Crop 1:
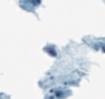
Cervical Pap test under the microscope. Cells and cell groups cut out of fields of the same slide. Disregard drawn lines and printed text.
{"finding": "Trichomonas vaginalis", "category": "organism"}
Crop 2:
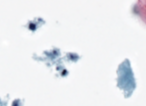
{"finding": "Trichomonas vaginalis", "category": "organism"}
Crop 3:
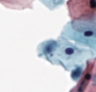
{"finding": "Trichomonas vaginalis", "category": "organism"}
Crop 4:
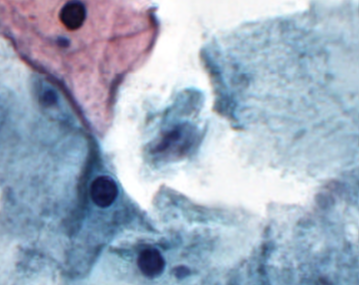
{"finding": "Trichomonas vaginalis", "category": "organism"}
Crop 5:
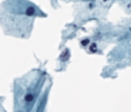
{"finding": "Trichomonas vaginalis", "category": "organism"}
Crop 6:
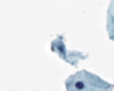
{"finding": "Trichomonas vaginalis", "category": "organism"}
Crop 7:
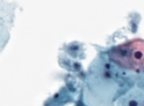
{"finding": "Trichomonas vaginalis", "category": "organism"}
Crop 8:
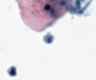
{"finding": "Trichomonas vaginalis", "category": "organism"}